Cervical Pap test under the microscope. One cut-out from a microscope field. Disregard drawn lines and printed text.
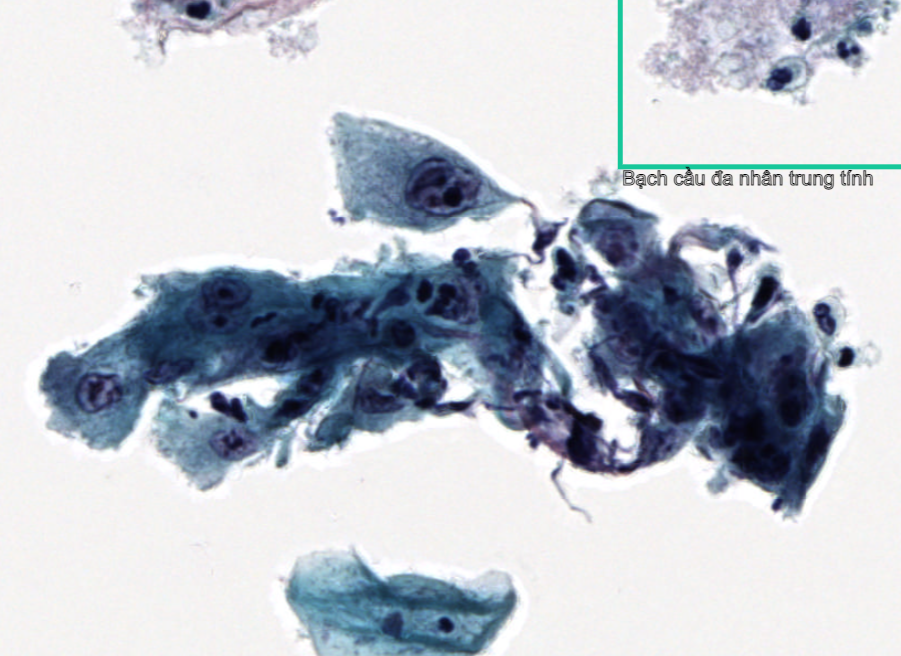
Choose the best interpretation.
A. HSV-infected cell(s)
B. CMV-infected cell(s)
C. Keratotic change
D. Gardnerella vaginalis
A. HSV-infected cell(s)